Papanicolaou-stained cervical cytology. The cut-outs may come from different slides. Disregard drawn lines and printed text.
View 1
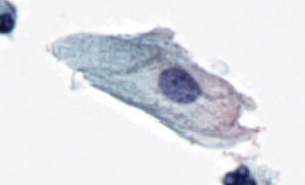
The finding here is intermediate squamous cell(s).
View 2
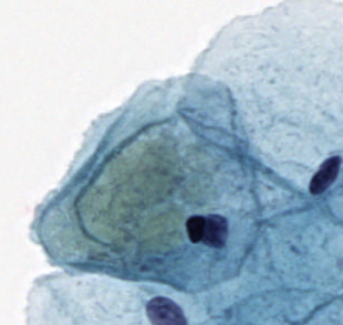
This shows superficial squamous cell(s).
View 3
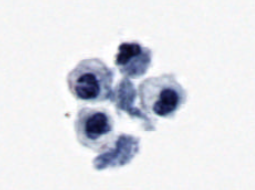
Read as neutrophil(s).